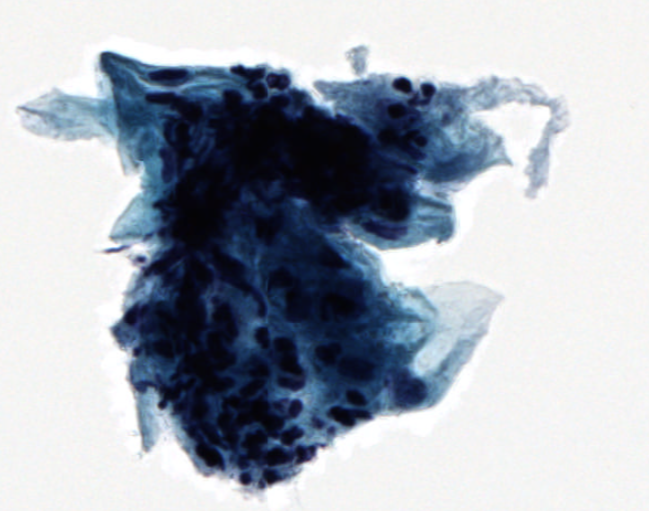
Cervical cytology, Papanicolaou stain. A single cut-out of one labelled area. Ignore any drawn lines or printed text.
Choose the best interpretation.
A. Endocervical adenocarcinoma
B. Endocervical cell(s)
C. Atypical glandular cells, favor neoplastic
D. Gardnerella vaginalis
B. Endocervical cell(s)